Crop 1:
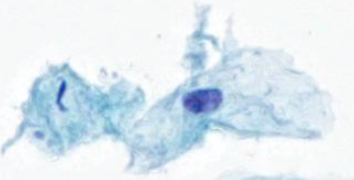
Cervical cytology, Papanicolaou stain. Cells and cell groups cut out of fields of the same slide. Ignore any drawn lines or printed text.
Finding: intermediate squamous cell(s)
Category: normal cellular component
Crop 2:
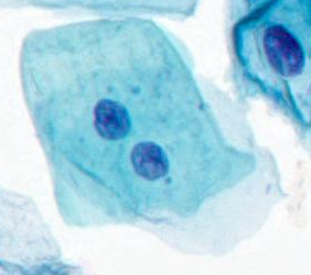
Finding: atypical squamous cells of undetermined significance (ASC-US)
Category: epithelial cell abnormality, squamous
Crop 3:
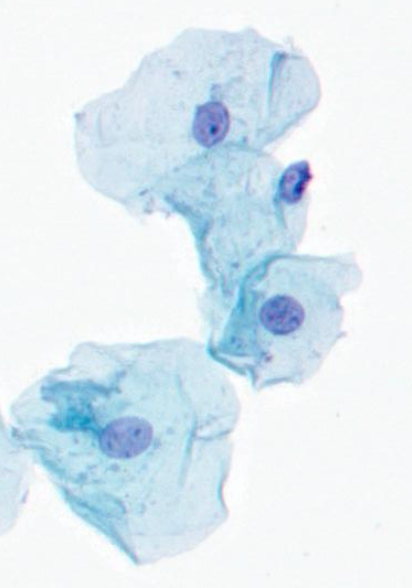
Finding: intermediate squamous cell(s)
Category: normal cellular component